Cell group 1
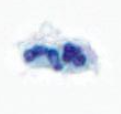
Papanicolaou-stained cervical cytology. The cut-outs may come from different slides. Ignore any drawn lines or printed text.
{"finding": "neutrophil(s)"}
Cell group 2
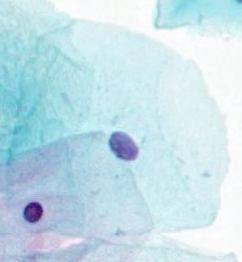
{"finding": "intermediate squamous cell(s)", "category": "normal cellular component"}
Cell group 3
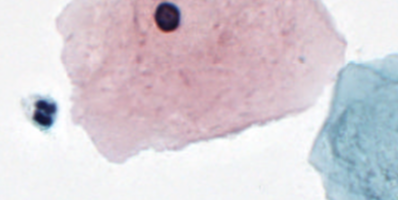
{"finding": "superficial squamous cell(s)", "category": "normal cellular component"}
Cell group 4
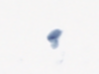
{"finding": "Trichomonas vaginalis", "category": "organism"}